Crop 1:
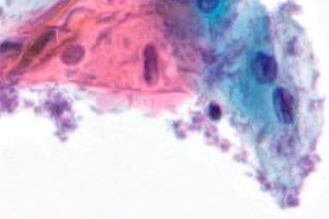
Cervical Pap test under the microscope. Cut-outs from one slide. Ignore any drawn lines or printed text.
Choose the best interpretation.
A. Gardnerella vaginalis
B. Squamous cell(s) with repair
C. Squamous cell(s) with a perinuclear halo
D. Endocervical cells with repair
A. Gardnerella vaginalis
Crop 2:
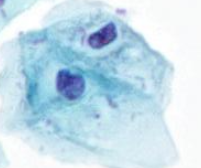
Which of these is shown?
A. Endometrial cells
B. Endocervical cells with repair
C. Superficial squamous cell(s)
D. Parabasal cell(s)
C. Superficial squamous cell(s)